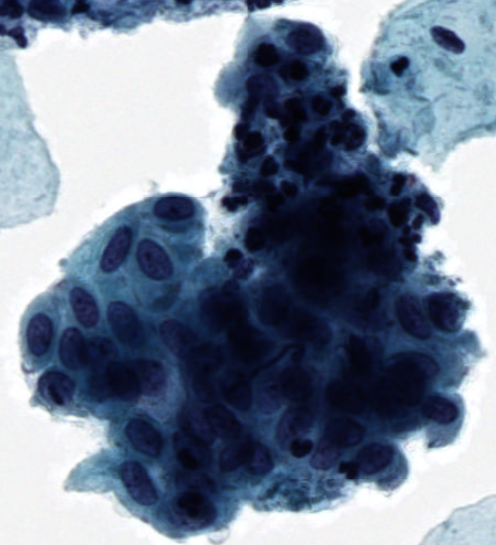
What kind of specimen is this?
Cervical Pap test under the microscope.
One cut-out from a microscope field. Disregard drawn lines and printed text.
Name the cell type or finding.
Squamous metaplasia.